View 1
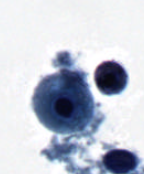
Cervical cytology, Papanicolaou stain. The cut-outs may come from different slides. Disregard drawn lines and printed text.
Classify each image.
Interpretation: parabasal cell(s).
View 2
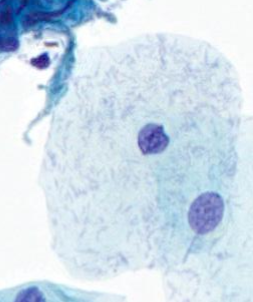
This shows atypical squamous cells of undetermined significance (ASC-US).
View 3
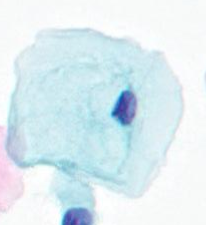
Interpretation: intermediate squamous cell(s).
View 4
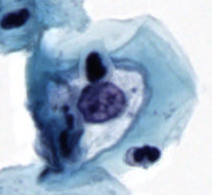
Seen here: low-grade squamous intraepithelial lesion (LSIL) (category: epithelial cell abnormality, squamous).
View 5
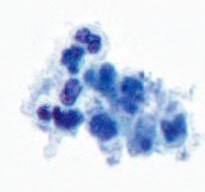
Neutrophil(s).